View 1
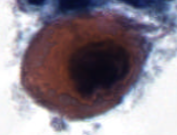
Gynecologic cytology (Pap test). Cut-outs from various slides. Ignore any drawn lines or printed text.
Read as ASC-H.
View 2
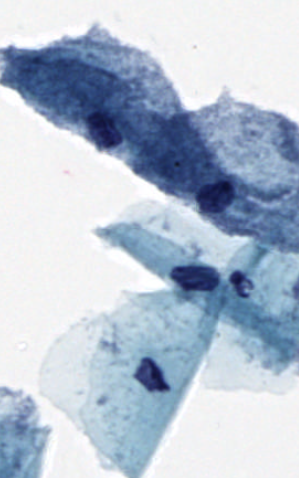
Gardnerella vaginalis. Category: organism.
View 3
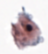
Seen here: keratotic change (category: non-neoplastic finding).
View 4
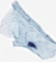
Seen here: superficial squamous cell(s) (category: normal cellular component).
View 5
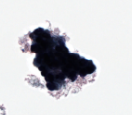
Interpretation: HSIL.
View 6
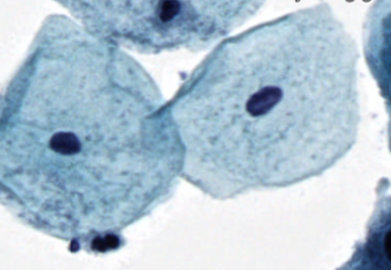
Read as intermediate squamous cell(s).
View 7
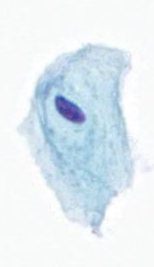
This shows intermediate squamous cell(s).
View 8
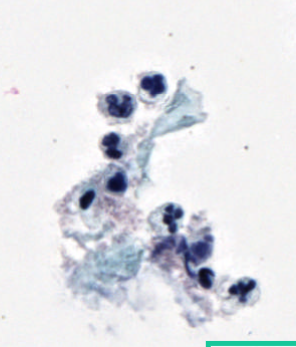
Neutrophil(s).